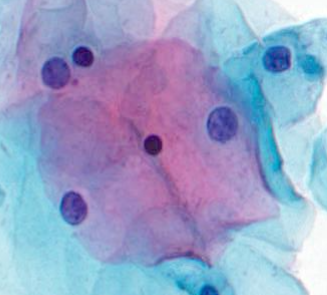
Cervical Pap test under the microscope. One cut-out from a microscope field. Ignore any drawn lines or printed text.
This shows superficial squamous cell(s).